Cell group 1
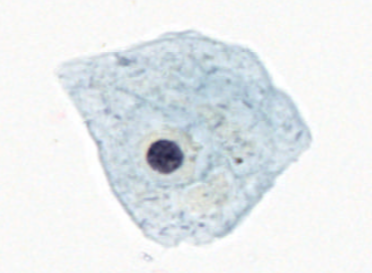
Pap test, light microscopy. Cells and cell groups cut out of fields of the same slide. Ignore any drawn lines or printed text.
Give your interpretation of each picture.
Interpretation: intermediate squamous cell(s).
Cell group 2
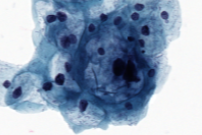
Atypical squamous cells of undetermined significance (ASC-US). Category: epithelial cell abnormality, squamous.
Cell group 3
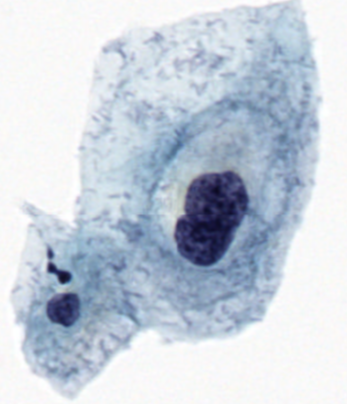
The finding here is LSIL.
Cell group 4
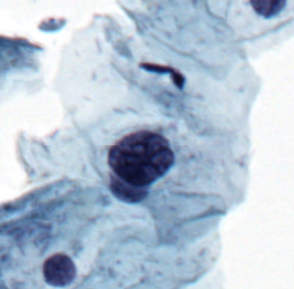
This shows atypical squamous cells of undetermined significance (ASC-US).
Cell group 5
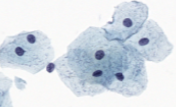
The finding here is intermediate squamous cell(s).